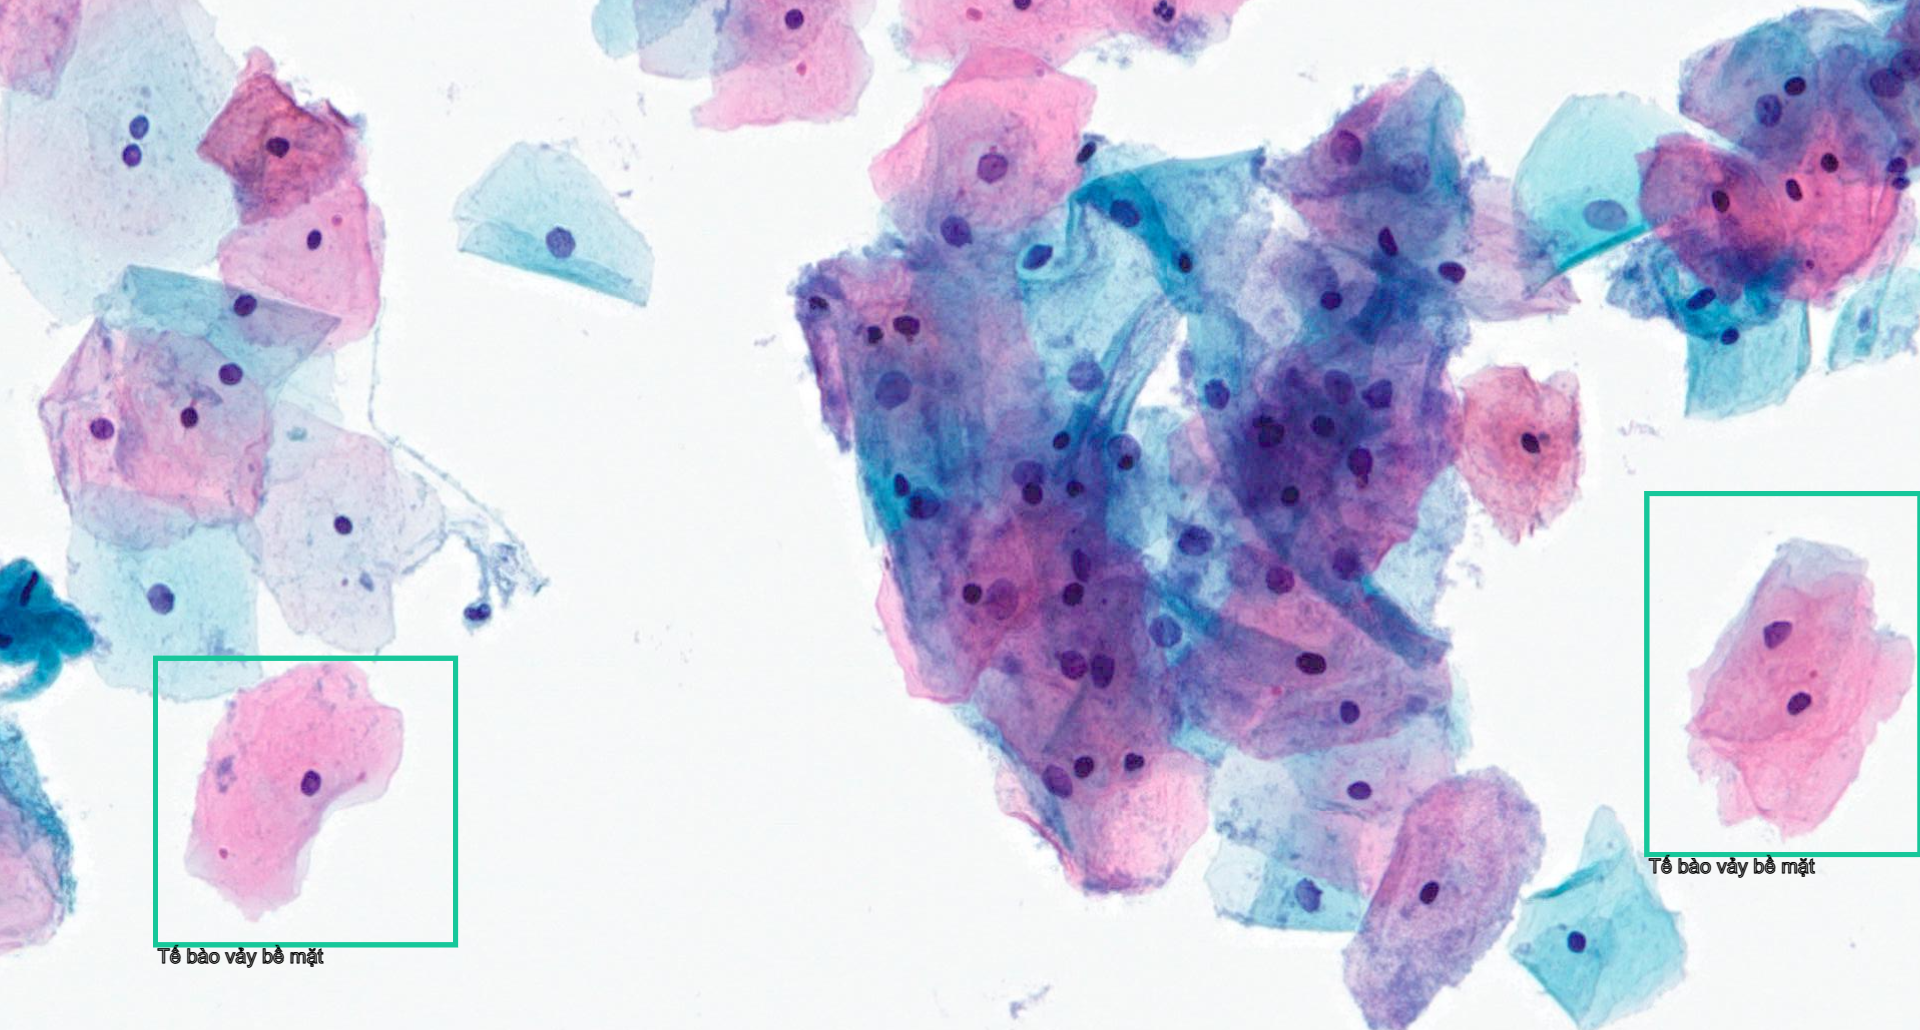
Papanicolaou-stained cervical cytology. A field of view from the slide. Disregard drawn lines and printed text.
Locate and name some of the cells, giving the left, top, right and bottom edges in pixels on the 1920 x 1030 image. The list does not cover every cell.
- left=13, top=254, right=361, bottom=570: superficial squamous cell(s)
- left=155, top=658, right=456, bottom=945: superficial squamous cell(s)
- left=431, top=121, right=688, bottom=338: intermediate squamous cell(s)
- left=1320, top=753, right=1728, bottom=1030: superficial squamous cell(s)
- left=1478, top=45, right=1730, bottom=300: intermediate squamous cell(s)
- left=1647, top=494, right=1920, bottom=855: superficial squamous cell(s)